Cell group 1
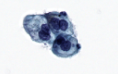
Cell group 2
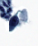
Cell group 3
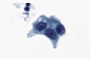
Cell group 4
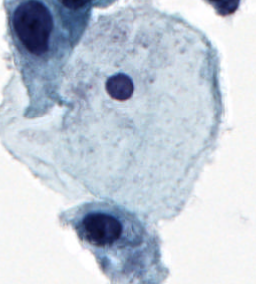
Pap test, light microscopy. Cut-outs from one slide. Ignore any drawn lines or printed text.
Cell group 1: LSIL
Cell group 2: high-grade squamous intraepithelial lesion (HSIL)
Cell group 3: LSIL
Cell group 4: superficial squamous cell(s)